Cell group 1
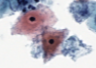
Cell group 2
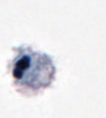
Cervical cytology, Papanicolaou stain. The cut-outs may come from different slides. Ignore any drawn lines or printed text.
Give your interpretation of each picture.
Cell group 1: Gardnerella vaginalis
Cell group 2: polymorphonuclear neutrophil(s)